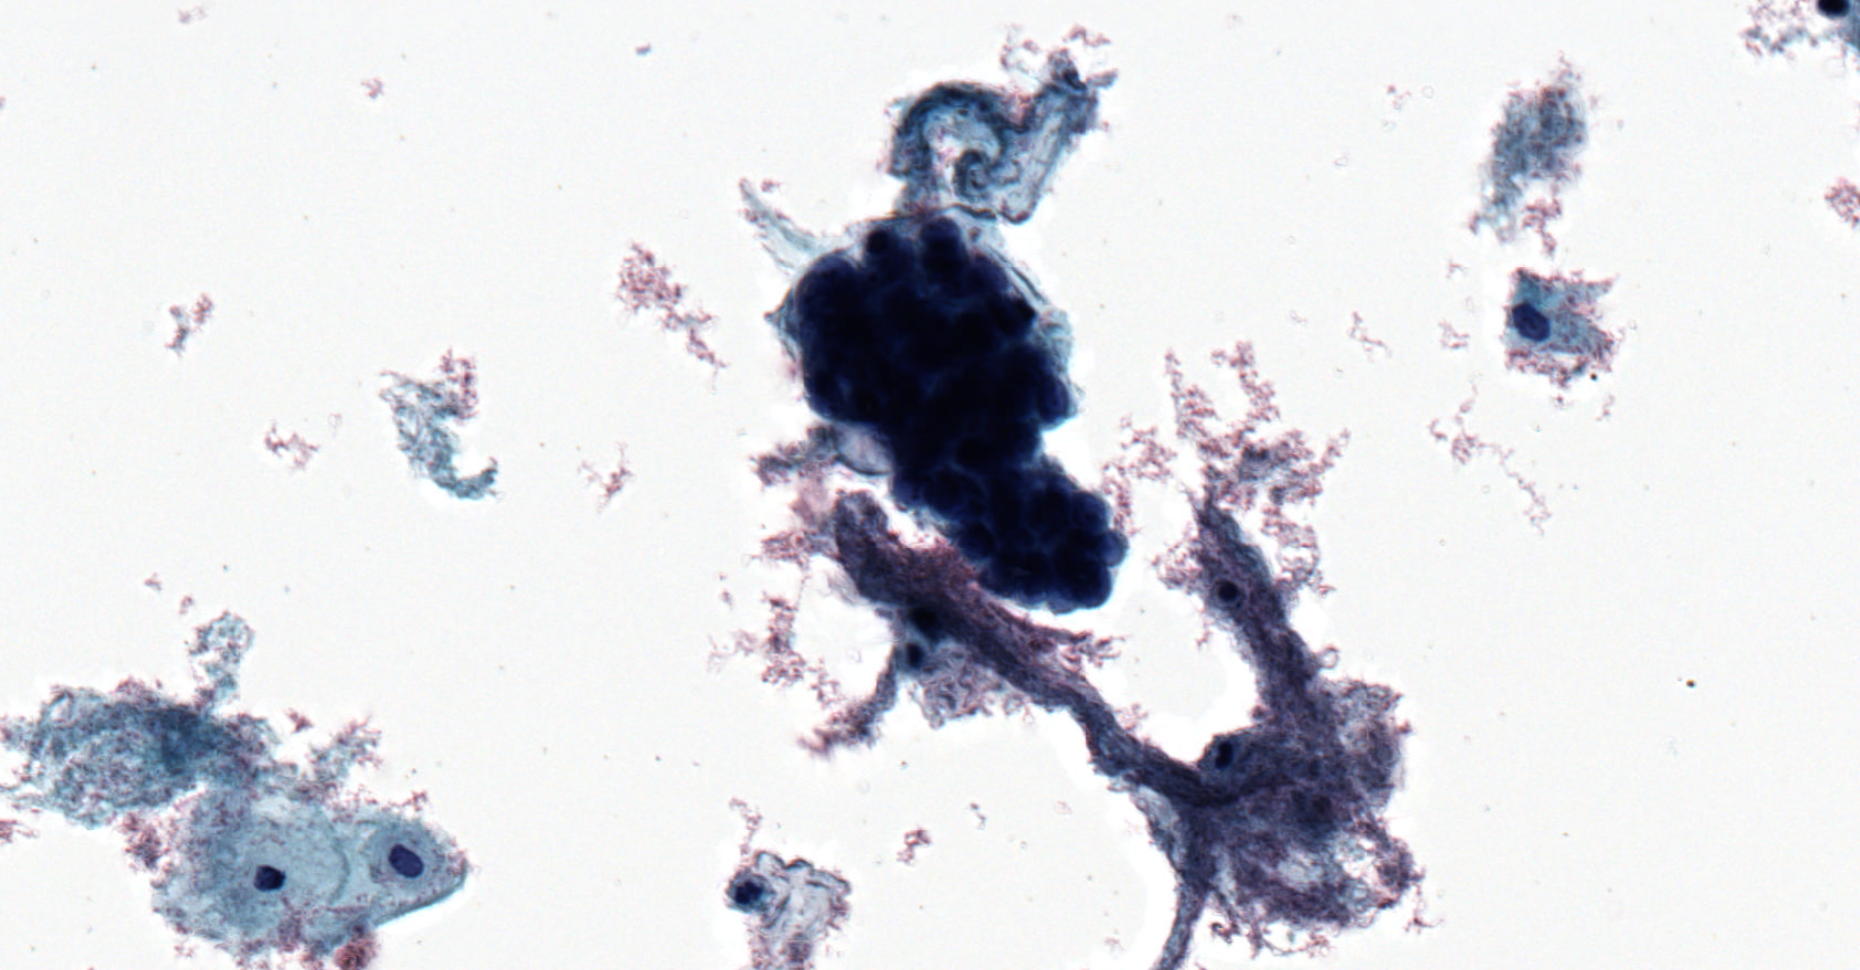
Pap test, light microscopy.
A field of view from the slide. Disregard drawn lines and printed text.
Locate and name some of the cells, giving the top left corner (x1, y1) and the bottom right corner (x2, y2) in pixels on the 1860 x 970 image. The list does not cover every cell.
Intermediate squamous cell(s) at x1=81, y1=709, x2=592, y2=970
Superficial squamous cell(s) at x1=710, y1=836, x2=923, y2=968
Intermediate squamous cell(s) at x1=1477, y1=222, x2=1696, y2=416